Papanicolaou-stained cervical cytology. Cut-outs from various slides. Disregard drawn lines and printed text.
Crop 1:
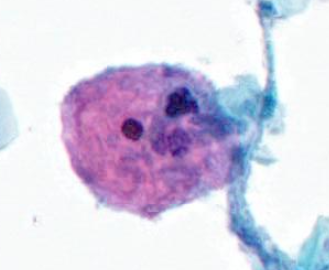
{"finding": "superficial squamous cell(s)", "category": "normal cellular component"}
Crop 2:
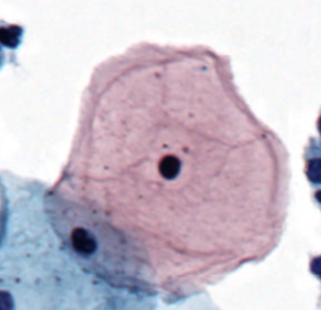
{"finding": "superficial squamous cell(s)", "category": "normal cellular component"}
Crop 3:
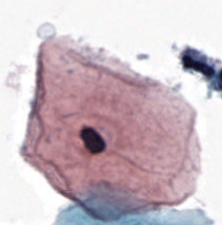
{"finding": "superficial squamous cell(s)", "category": "normal cellular component"}
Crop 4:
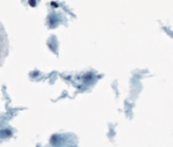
{"finding": "Trichomonas vaginalis", "category": "organism"}